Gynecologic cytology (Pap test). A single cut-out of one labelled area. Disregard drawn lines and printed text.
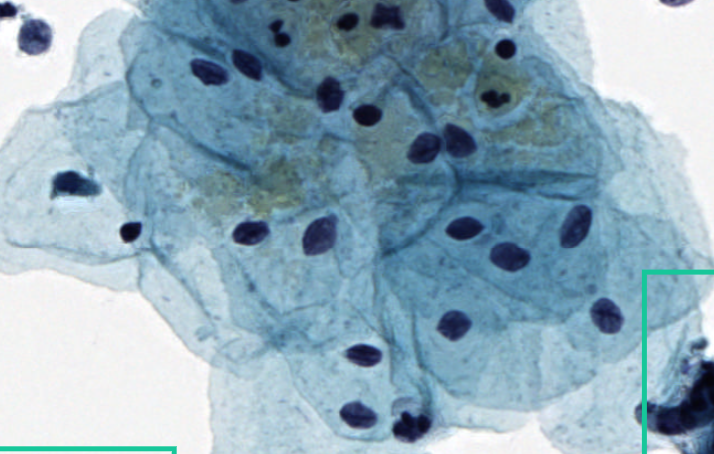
Finding: intermediate squamous cell(s)
Category: normal cellular component